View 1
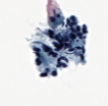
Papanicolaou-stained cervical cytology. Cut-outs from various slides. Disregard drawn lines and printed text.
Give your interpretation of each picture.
Polymorphonuclear neutrophil(s).
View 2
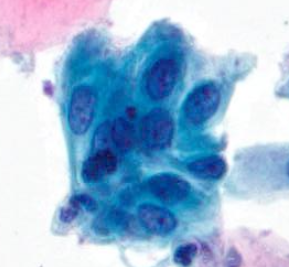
The finding here is ASC-H.
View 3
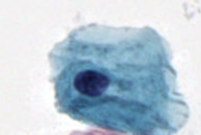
The finding here is intermediate squamous cell(s).